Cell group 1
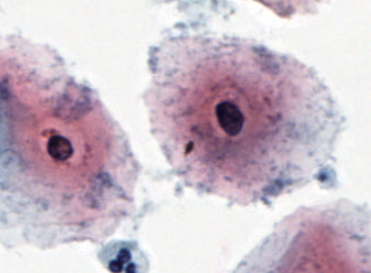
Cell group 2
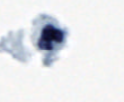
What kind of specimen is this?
Pap test, light microscopy.
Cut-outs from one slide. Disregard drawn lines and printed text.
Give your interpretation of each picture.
Cell group 1: Gardnerella vaginalis
Cell group 2: neutrophil(s)